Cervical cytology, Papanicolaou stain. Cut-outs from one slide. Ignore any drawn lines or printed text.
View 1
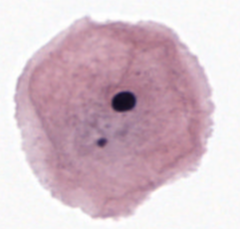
{"finding": "superficial squamous cell(s)", "category": "normal cellular component"}
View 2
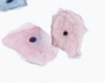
{"finding": "superficial squamous cell(s)", "category": "normal cellular component"}
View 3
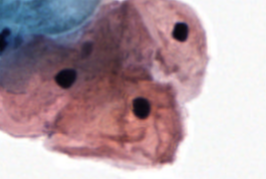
{"finding": "superficial squamous cell(s)", "category": "normal cellular component"}